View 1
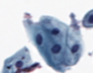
Cervical Pap test under the microscope.
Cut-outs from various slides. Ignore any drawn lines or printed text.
The finding here is intermediate squamous cell(s).
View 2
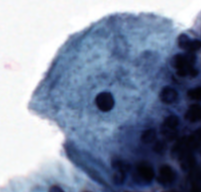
Read as superficial squamous cell(s).
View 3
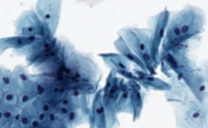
Seen here: Candida spp. (category: organism).
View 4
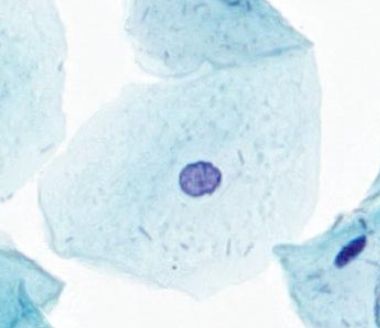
Seen here: superficial squamous cell(s) (category: normal cellular component).